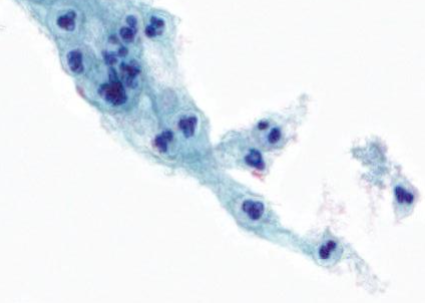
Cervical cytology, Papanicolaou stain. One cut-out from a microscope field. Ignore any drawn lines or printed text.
{"finding": "neutrophil(s)"}